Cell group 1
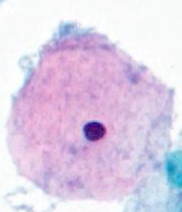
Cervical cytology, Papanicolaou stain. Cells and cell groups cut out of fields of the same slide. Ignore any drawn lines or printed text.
Read as superficial squamous cell(s).
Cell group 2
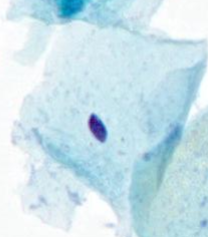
This shows intermediate squamous cell(s).
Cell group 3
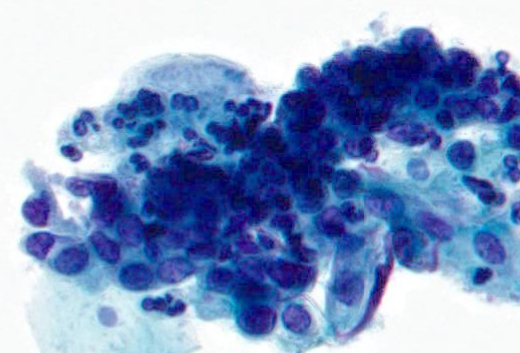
Squamous metaplasia.